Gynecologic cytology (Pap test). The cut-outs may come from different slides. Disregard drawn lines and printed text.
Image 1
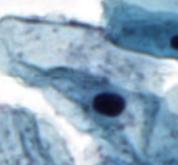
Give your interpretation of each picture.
Seen here: superficial squamous cell(s) (category: normal cellular component).
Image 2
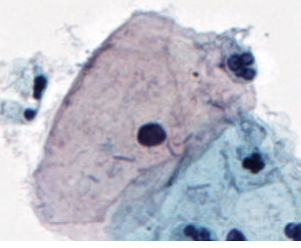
Superficial squamous cell(s).
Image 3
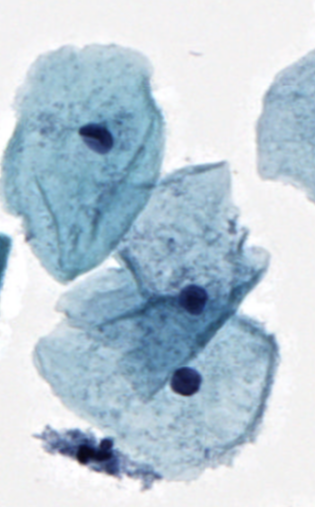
Intermediate squamous cell(s). Category: normal cellular component.
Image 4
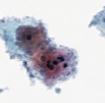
The finding here is Gardnerella vaginalis (shift in flora suggestive of bacterial vaginosis).